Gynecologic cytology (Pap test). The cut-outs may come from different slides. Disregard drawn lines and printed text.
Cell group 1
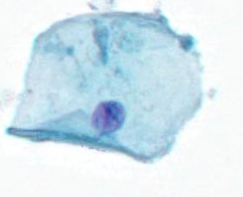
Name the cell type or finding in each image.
Seen here: intermediate squamous cell(s) (category: normal cellular component).
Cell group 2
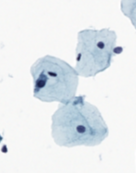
This shows superficial squamous cell(s).
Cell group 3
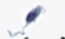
Interpretation: endocervical cell(s).
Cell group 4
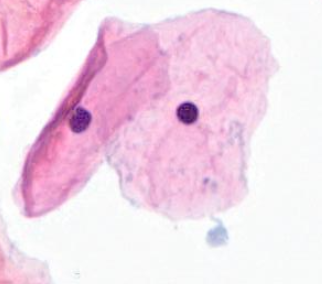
Seen here: superficial squamous cell(s) (category: normal cellular component).
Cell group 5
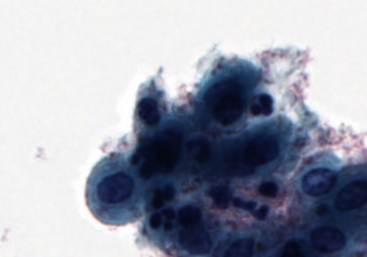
This shows parabasal cell(s).
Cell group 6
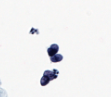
Read as ASC-H.